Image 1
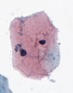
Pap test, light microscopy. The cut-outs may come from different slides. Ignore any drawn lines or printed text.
{"finding": "superficial squamous cell(s)", "category": "normal cellular component"}
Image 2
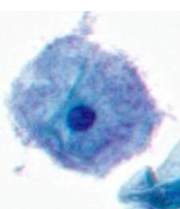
{"finding": "Gardnerella vaginalis", "category": "organism"}